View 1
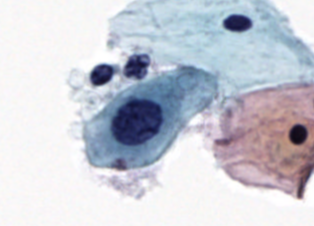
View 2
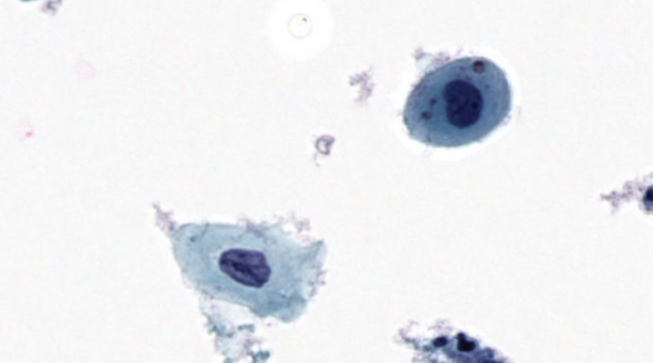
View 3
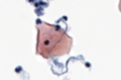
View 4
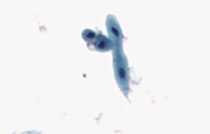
Gynecologic cytology (Pap test).
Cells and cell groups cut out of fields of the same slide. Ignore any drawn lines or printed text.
View 1: low-grade squamous intraepithelial lesion (LSIL)
View 2: low-grade squamous intraepithelial lesion (LSIL)
View 3: keratotic change
View 4: squamous metaplasia